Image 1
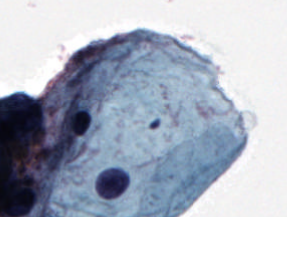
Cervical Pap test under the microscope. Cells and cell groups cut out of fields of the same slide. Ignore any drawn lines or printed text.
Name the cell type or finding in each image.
Intermediate squamous cell(s). Category: normal cellular component.
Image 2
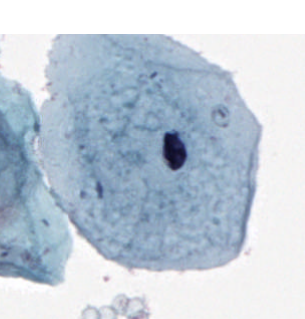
Intermediate squamous cell(s). Category: normal cellular component.
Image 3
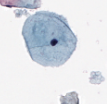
This shows intermediate squamous cell(s).
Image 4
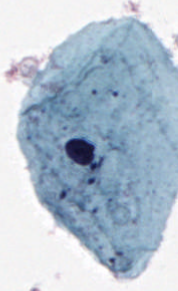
Intermediate squamous cell(s).